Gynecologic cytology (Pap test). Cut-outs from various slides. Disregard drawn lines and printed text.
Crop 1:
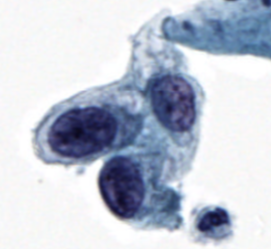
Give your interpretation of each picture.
Read as high-grade squamous intraepithelial lesion (HSIL).
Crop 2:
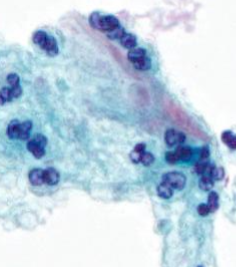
Polymorphonuclear neutrophil(s).
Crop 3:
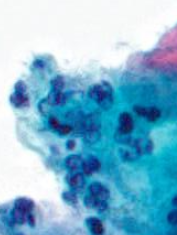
The finding here is polymorphonuclear neutrophil(s).